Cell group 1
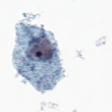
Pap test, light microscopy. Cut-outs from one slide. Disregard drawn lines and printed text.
{"finding": "Gardnerella vaginalis", "category": "organism"}
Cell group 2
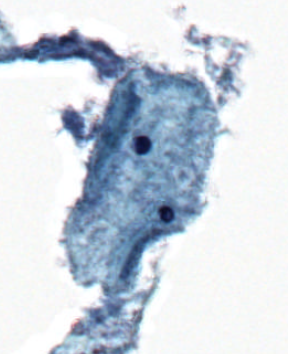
{"finding": "Gardnerella vaginalis", "category": "organism"}